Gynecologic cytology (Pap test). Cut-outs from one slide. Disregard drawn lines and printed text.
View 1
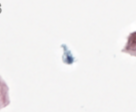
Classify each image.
This shows Trichomonas vaginalis.
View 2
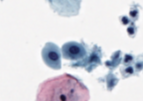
Parabasal cell(s). Category: normal cellular component.
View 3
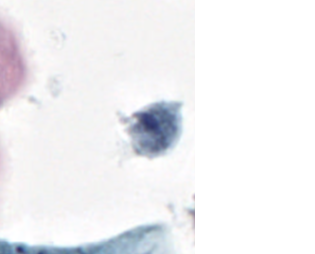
Interpretation: Trichomonas vaginalis.
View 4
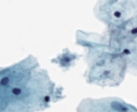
Trichomonas vaginalis. Category: organism.
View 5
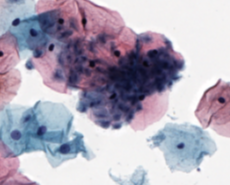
Read as Trichomonas vaginalis.
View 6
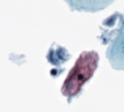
Read as Trichomonas vaginalis.